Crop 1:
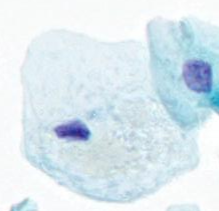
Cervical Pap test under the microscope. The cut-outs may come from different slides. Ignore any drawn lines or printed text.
Finding: intermediate squamous cell(s)
Category: normal cellular component
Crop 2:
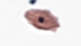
Finding: superficial squamous cell(s)
Category: normal cellular component